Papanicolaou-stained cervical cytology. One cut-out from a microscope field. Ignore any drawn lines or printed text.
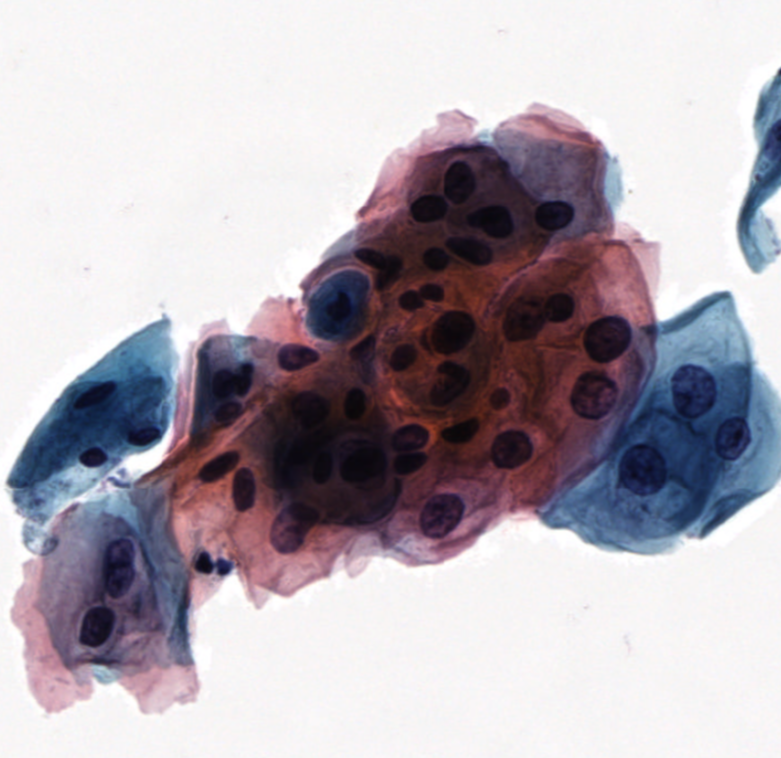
Seen here: low-grade squamous intraepithelial lesion (LSIL) (category: epithelial cell abnormality, squamous).